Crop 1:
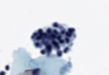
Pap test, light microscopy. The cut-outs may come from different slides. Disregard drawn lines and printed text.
Seen here: endocervical cell(s) (category: normal cellular component).
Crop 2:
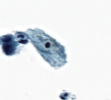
Intermediate squamous cell(s).
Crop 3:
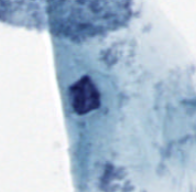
Superficial squamous cell(s). Category: normal cellular component.
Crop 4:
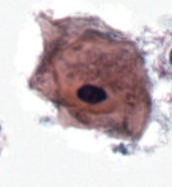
Interpretation: superficial squamous cell(s).
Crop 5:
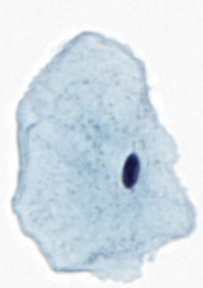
Interpretation: superficial squamous cell(s).
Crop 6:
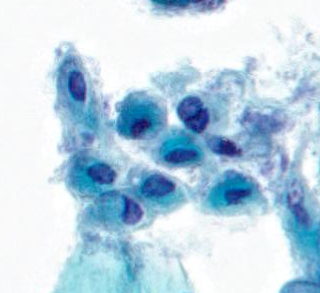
Interpretation: parabasal cell(s).